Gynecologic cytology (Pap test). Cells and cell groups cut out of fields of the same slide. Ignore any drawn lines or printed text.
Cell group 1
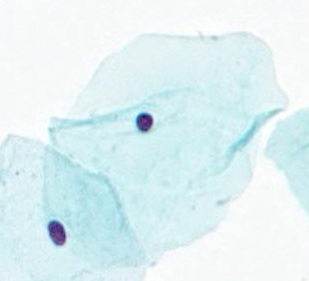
This shows superficial squamous cell(s).
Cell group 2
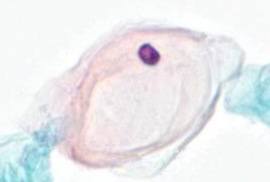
The finding here is superficial squamous cell(s).